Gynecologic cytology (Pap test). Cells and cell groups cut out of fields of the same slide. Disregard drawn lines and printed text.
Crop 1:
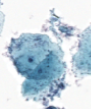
Interpretation: shift in flora suggestive of bacterial vaginosis.
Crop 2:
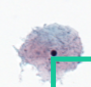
This shows shift in flora suggestive of bacterial vaginosis.
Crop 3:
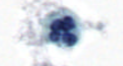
Read as neutrophil(s).
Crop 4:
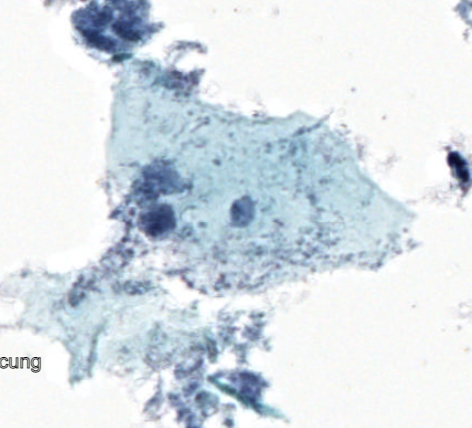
This shows shift in flora suggestive of bacterial vaginosis.
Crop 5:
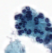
Read as neutrophil(s).